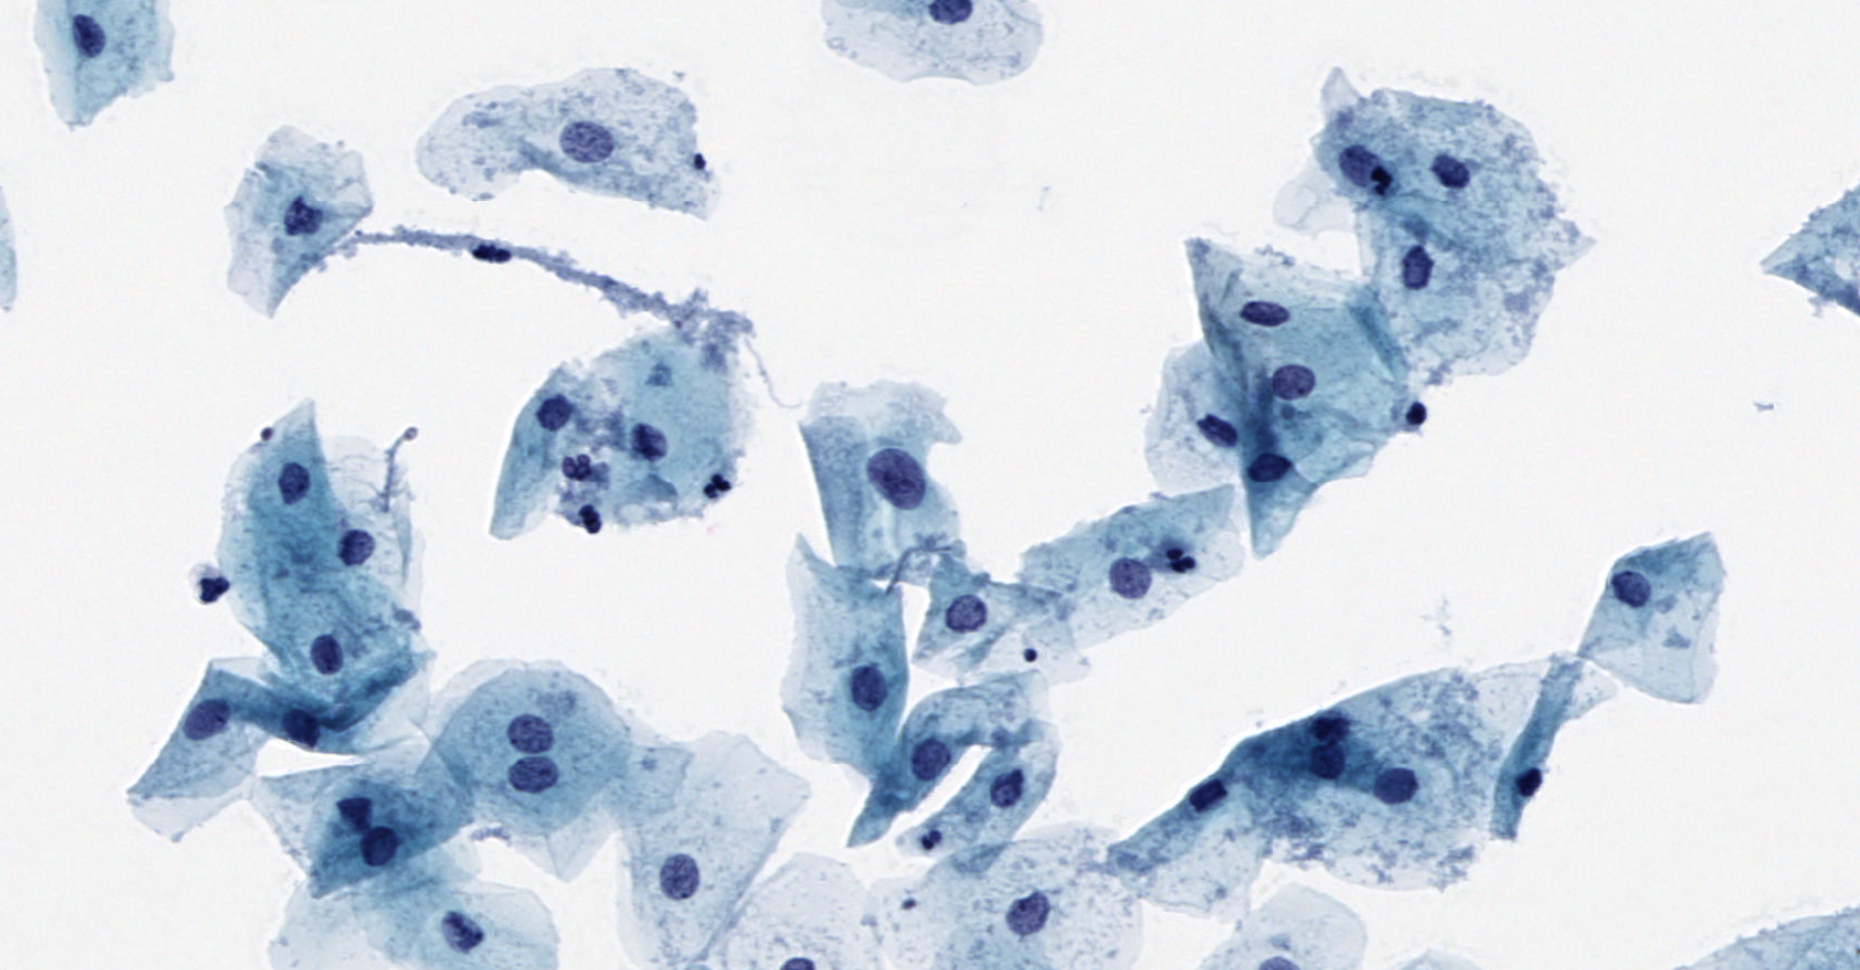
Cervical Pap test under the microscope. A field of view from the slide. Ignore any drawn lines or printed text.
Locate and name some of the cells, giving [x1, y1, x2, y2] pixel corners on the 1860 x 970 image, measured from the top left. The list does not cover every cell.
- [24, 1, 172, 139]: intermediate squamous cell(s)
- [138, 652, 454, 970]: intermediate squamous cell(s)
- [164, 381, 461, 650]: Candida spp.
- [212, 95, 380, 346]: intermediate squamous cell(s)
- [393, 56, 763, 263]: intermediate squamous cell(s)
- [472, 661, 784, 970]: intermediate squamous cell(s)
- [483, 298, 776, 624]: intermediate squamous cell(s)
- [782, 386, 1152, 866]: Candida spp.
- [1171, 90, 1685, 532]: intermediate squamous cell(s)
- [1176, 694, 1497, 970]: intermediate squamous cell(s)
- [1578, 536, 1755, 716]: intermediate squamous cell(s)